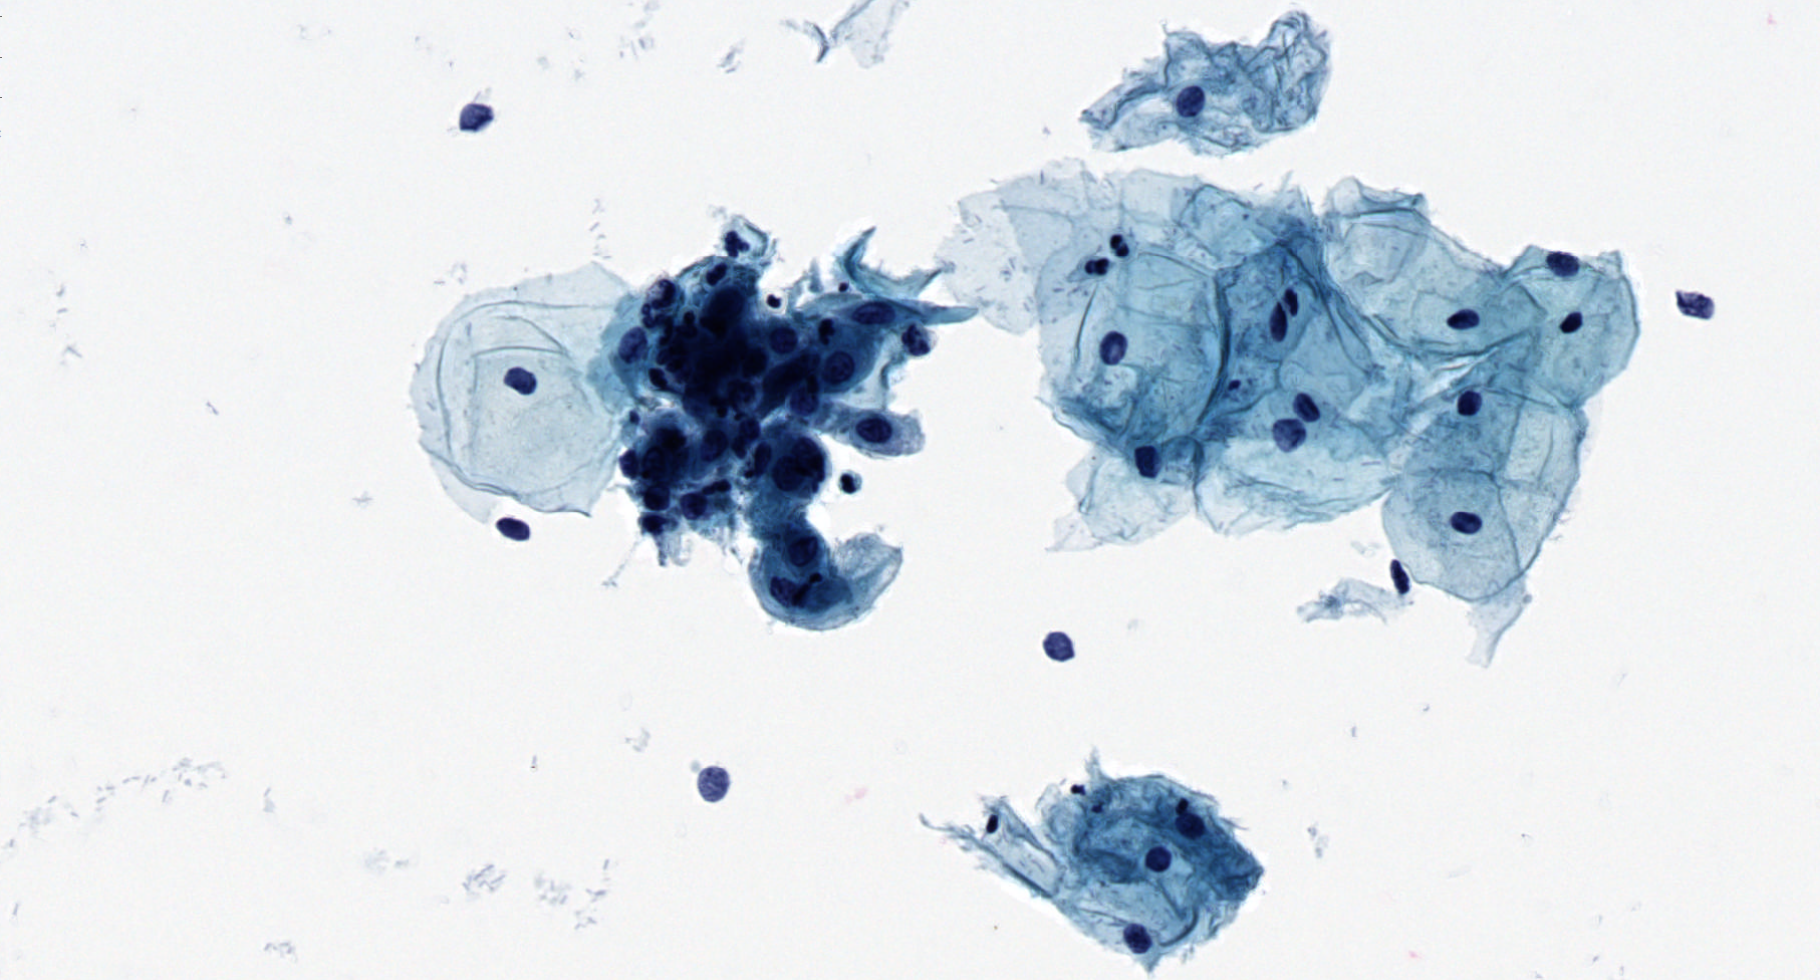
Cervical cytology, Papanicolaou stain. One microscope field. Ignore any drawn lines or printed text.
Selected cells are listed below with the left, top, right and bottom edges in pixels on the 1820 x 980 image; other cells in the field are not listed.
Intermediate squamous cell(s) at left=360, top=229, right=654, bottom=517
Lymphocyte(s) at left=407, top=52, right=546, bottom=157
Squamous metaplasia at left=531, top=184, right=993, bottom=729
Lymphocyte(s) at left=681, top=754, right=758, bottom=820
Squamous metaplasia at left=718, top=507, right=946, bottom=663
Squamous metaplasia at left=808, top=384, right=937, bottom=470
Intermediate squamous cell(s) at left=930, top=165, right=1653, bottom=696
Intermediate squamous cell(s) at left=1077, top=8, right=1341, bottom=157
Intermediate squamous cell(s) at left=1303, top=178, right=1561, bottom=363
Lymphocyte(s) at left=1662, top=262, right=1745, bottom=351